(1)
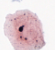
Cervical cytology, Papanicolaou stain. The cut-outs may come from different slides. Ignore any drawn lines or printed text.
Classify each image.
The finding here is superficial squamous cell(s).
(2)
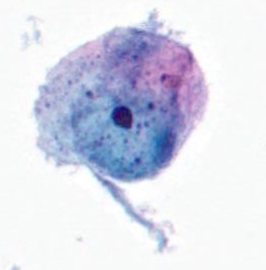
Gardnerella vaginalis.
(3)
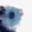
This shows parabasal cell(s).
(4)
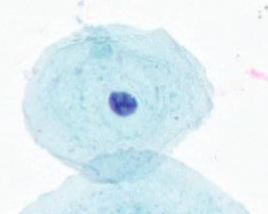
Intermediate squamous cell(s).
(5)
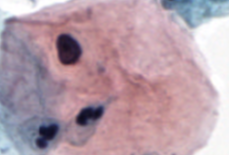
Seen here: superficial squamous cell(s) (category: normal cellular component).